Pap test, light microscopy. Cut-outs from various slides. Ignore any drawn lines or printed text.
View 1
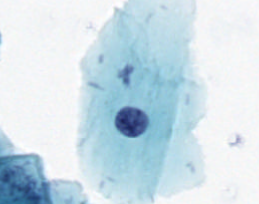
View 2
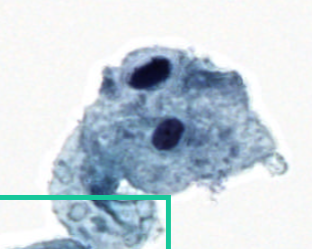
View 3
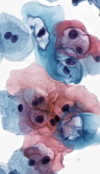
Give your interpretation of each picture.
View 1: intermediate squamous cell(s)
View 2: intermediate squamous cell(s)
View 3: low-grade squamous intraepithelial lesion (LSIL)